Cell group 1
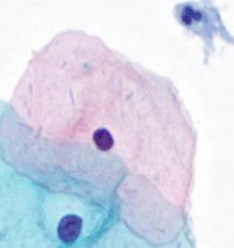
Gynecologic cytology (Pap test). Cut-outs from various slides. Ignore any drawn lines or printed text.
{"finding": "superficial squamous cell(s)", "category": "normal cellular component"}
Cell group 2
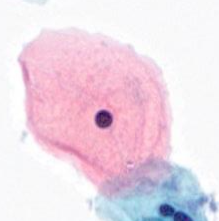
{"finding": "superficial squamous cell(s)", "category": "normal cellular component"}